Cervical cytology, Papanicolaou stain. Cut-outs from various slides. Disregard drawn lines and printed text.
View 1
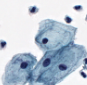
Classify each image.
The finding here is intermediate squamous cell(s).
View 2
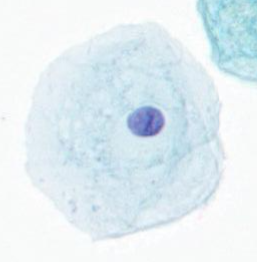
Seen here: intermediate squamous cell(s) (category: normal cellular component).
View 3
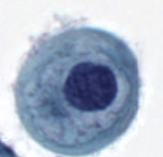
The finding here is squamous metaplasia.
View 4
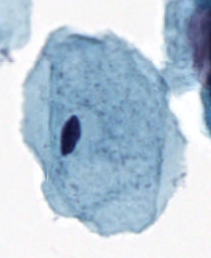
This shows intermediate squamous cell(s).
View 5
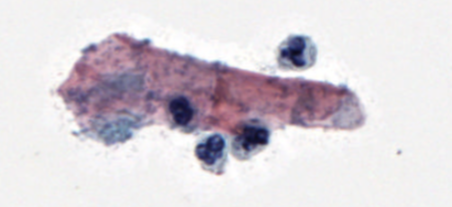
Interpretation: superficial squamous cell(s).